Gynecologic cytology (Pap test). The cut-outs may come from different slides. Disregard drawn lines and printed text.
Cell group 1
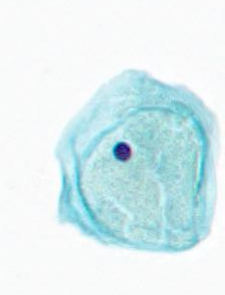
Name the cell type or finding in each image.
Seen here: superficial squamous cell(s) (category: normal cellular component).
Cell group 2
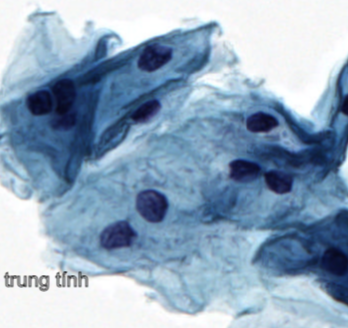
Interpretation: intermediate squamous cell(s).
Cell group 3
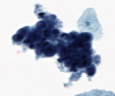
The finding here is atypical squamous cells, cannot exclude HSIL (ASC-H).
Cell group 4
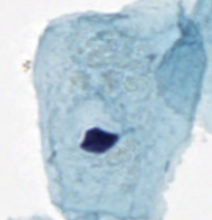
Superficial squamous cell(s). Category: normal cellular component.
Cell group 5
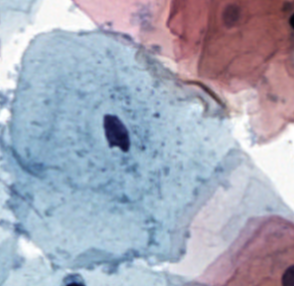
The finding here is superficial squamous cell(s).
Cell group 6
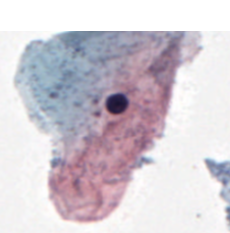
Seen here: superficial squamous cell(s) (category: normal cellular component).